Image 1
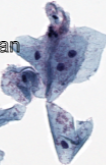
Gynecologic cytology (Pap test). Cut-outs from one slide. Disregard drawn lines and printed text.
Read as intermediate squamous cell(s).
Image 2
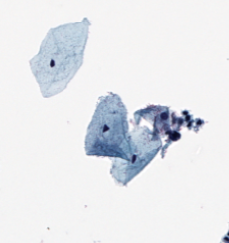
This shows intermediate squamous cell(s).
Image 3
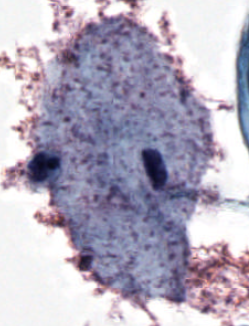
The finding here is Gardnerella vaginalis (shift in flora suggestive of bacterial vaginosis).